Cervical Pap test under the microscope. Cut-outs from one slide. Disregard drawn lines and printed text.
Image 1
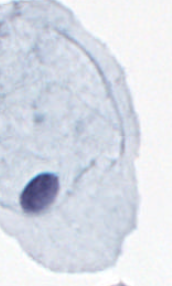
{"finding": "intermediate squamous cell(s)", "category": "normal cellular component"}
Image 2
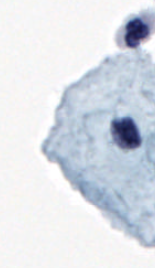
{"finding": "superficial squamous cell(s)", "category": "normal cellular component"}
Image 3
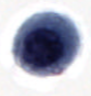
{"finding": "ASC-H", "category": "epithelial cell abnormality, squamous"}